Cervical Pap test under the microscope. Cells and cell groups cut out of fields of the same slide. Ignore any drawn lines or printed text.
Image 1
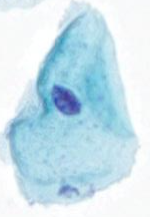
The finding here is intermediate squamous cell(s).
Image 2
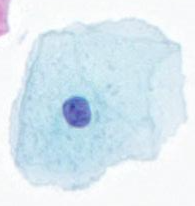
This shows intermediate squamous cell(s).
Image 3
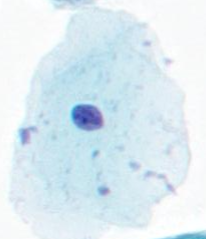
This shows intermediate squamous cell(s).
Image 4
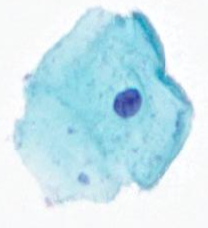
Intermediate squamous cell(s).
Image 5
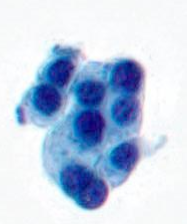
Seen here: endocervical glandular cell(s) (category: normal cellular component).